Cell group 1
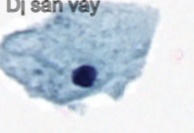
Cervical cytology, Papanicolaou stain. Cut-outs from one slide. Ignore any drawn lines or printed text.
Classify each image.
This shows intermediate squamous cell(s).
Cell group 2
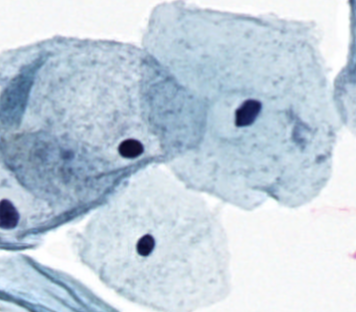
This shows superficial squamous cell(s).